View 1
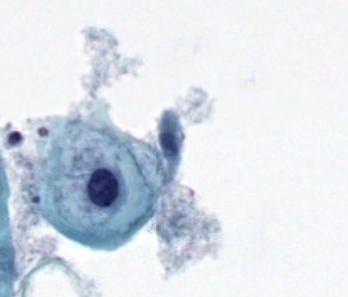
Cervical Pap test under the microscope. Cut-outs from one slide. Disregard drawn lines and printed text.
Read as Trichomonas vaginalis.
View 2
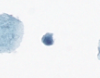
Read as Trichomonas vaginalis.
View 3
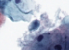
Read as Trichomonas vaginalis.
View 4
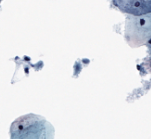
Trichomonas vaginalis.
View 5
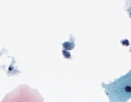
Trichomonas vaginalis.
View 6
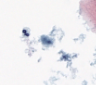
Read as Trichomonas vaginalis.